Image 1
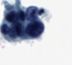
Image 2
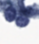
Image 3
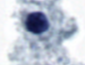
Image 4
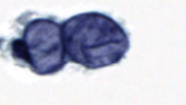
Papanicolaou-stained cervical cytology.
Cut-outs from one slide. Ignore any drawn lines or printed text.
{"image_1": "HSIL", "image_2": "HSIL", "image_3": "lymphocyte(s)", "image_4": "endometrial cells"}